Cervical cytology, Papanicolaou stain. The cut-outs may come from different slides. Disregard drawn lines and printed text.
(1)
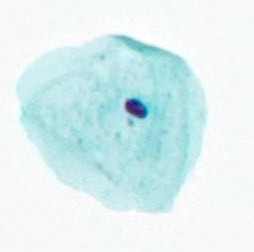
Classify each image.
Superficial squamous cell(s). Category: normal cellular component.
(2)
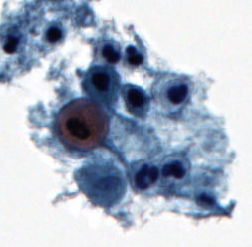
Read as parabasal cell(s).
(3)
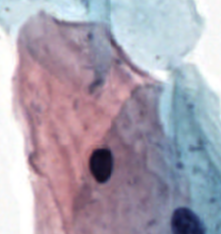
Superficial squamous cell(s).
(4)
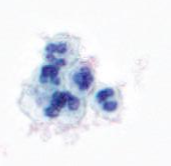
Interpretation: neutrophil(s).
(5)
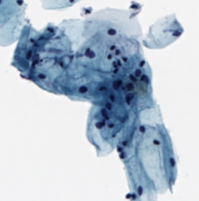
This shows intermediate squamous cell(s).
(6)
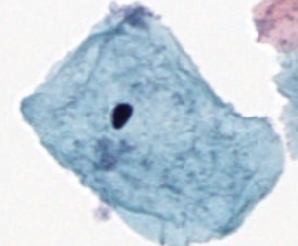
Superficial squamous cell(s).